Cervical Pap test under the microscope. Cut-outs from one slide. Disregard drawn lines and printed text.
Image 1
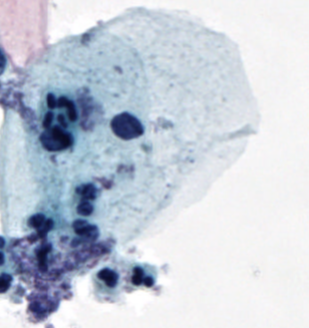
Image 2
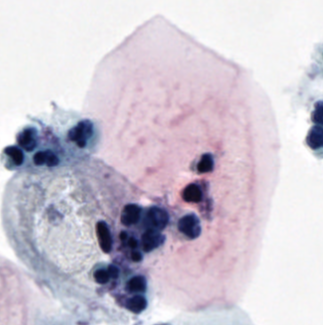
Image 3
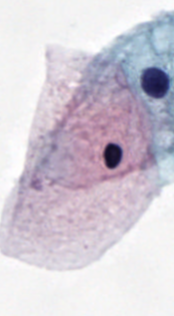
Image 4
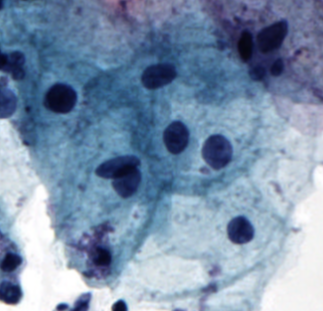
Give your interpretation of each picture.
Image 1: superficial squamous cell(s)
Image 2: superficial squamous cell(s)
Image 3: superficial squamous cell(s)
Image 4: intermediate squamous cell(s)